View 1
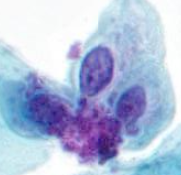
Cervical Pap test under the microscope.
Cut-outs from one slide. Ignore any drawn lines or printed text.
Seen here: ASC-US (category: epithelial cell abnormality, squamous).
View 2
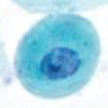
Squamous metaplasia.
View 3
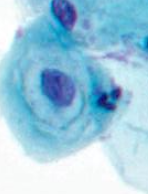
This shows LSIL.
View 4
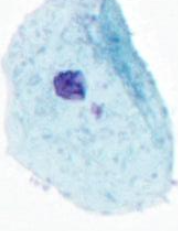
The finding here is Gardnerella vaginalis (shift in flora suggestive of bacterial vaginosis).
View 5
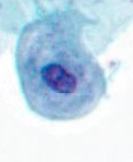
Squamous metaplasia.
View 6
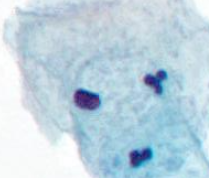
Interpretation: superficial squamous cell(s).